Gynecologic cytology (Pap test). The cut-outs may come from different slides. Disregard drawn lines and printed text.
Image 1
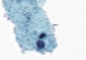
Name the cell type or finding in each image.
Seen here: Gardnerella vaginalis (category: organism).
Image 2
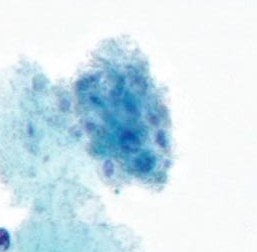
Interpretation: Trichomonas vaginalis.
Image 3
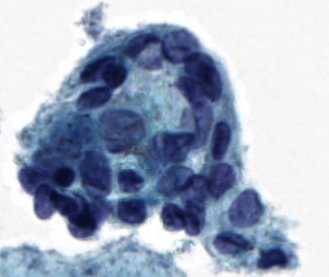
This shows high-grade squamous intraepithelial lesion (HSIL).
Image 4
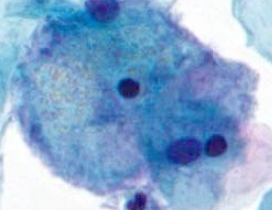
This shows Gardnerella vaginalis.
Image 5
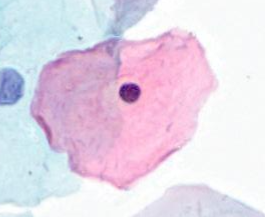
Superficial squamous cell(s). Category: normal cellular component.